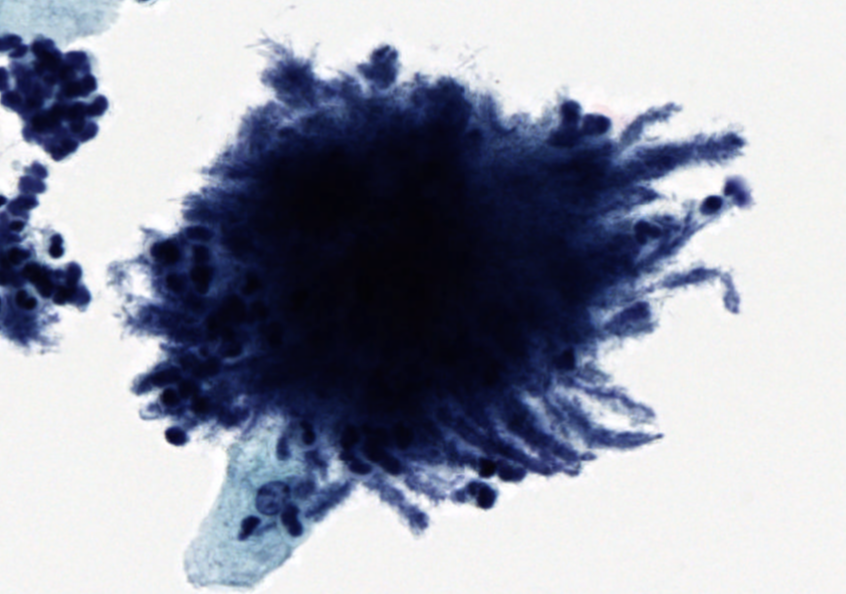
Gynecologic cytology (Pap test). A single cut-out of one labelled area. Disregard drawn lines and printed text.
Finding: Actinomyces spp.
Category: organism